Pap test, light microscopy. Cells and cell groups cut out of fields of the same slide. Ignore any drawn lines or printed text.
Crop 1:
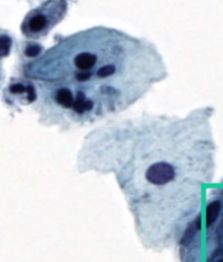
The finding here is intermediate squamous cell(s).
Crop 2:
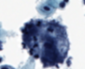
Shift in flora suggestive of bacterial vaginosis.
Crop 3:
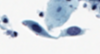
Interpretation: ASC-H.
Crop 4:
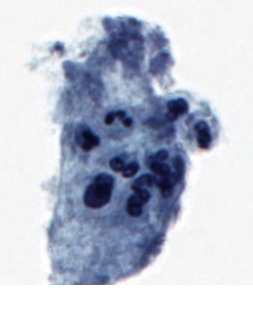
Read as shift in flora suggestive of bacterial vaginosis.
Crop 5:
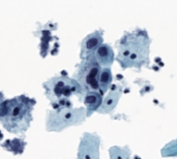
Seen here: ASC-H (category: epithelial cell abnormality, squamous).
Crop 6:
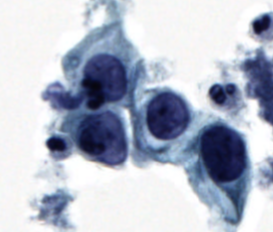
This shows ASC-H.